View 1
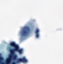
Gynecologic cytology (Pap test).
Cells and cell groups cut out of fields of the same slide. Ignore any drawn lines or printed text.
Finding: squamous metaplasia
Category: non-neoplastic finding
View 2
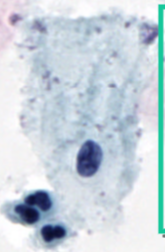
Finding: intermediate squamous cell(s)
Category: normal cellular component
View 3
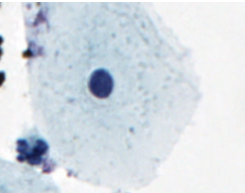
Finding: superficial squamous cell(s)
Category: normal cellular component
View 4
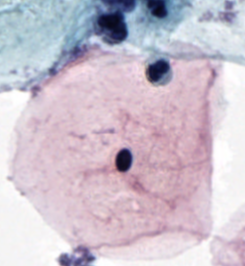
Finding: superficial squamous cell(s)
Category: normal cellular component